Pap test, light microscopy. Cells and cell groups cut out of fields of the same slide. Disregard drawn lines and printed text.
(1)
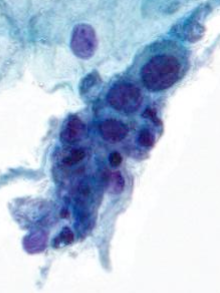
Finding: HSIL
Category: epithelial cell abnormality, squamous
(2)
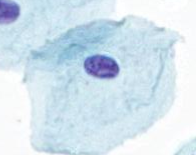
Finding: intermediate squamous cell(s)
Category: normal cellular component
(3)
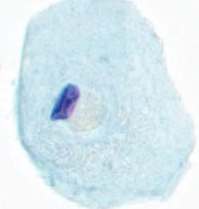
Finding: intermediate squamous cell(s)
Category: normal cellular component
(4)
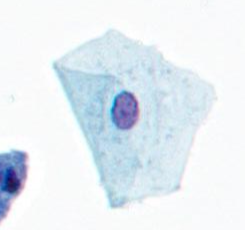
Finding: intermediate squamous cell(s)
Category: normal cellular component
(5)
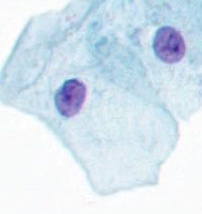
Finding: intermediate squamous cell(s)
Category: normal cellular component
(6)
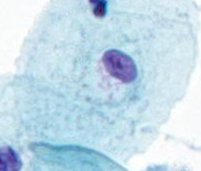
Finding: intermediate squamous cell(s)
Category: normal cellular component